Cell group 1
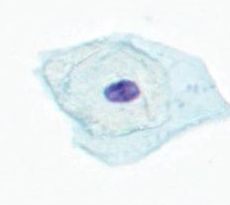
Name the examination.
Pap test, light microscopy.
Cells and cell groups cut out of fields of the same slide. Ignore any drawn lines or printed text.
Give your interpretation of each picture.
Interpretation: intermediate squamous cell(s).
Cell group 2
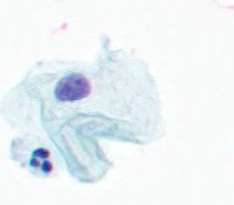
This shows intermediate squamous cell(s).
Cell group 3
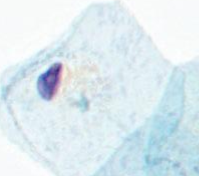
Read as intermediate squamous cell(s).
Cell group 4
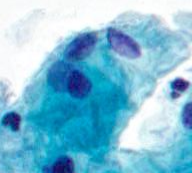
Read as ASC-US.
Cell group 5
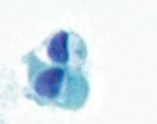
Read as endocervical glandular cell(s).
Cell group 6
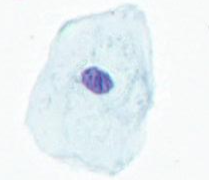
Read as intermediate squamous cell(s).